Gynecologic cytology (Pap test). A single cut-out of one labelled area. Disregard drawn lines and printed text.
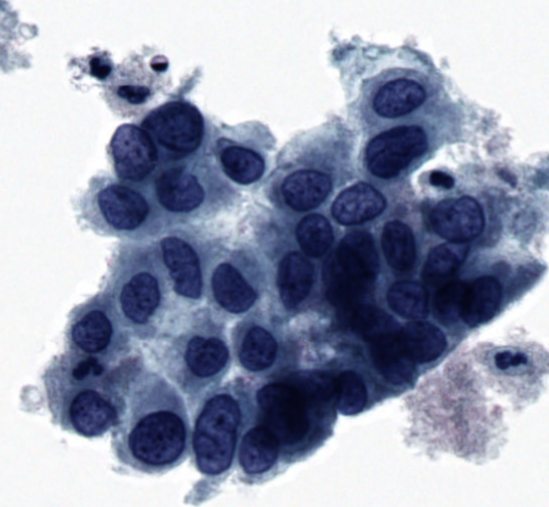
Finding: HSIL
Category: epithelial cell abnormality, squamous